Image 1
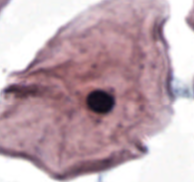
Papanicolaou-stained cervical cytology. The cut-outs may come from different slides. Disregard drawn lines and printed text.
Finding: superficial squamous cell(s)
Category: normal cellular component
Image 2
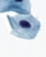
Finding: atypical squamous cells of undetermined significance (ASC-US)
Category: epithelial cell abnormality, squamous
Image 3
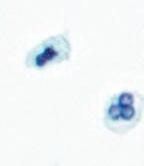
Finding: polymorphonuclear neutrophil(s)
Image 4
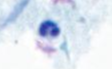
Finding: polymorphonuclear neutrophil(s)